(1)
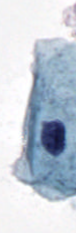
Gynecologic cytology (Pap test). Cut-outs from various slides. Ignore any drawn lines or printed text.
Interpretation: intermediate squamous cell(s).
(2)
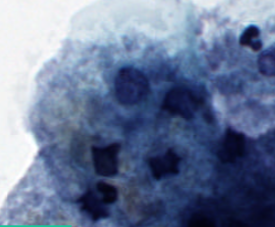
This shows shift in flora suggestive of bacterial vaginosis.
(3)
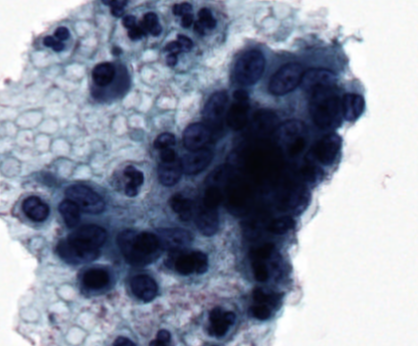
Endometrial cells with repair.
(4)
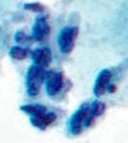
This shows neutrophil(s).
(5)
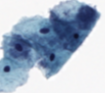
This shows shift in flora suggestive of bacterial vaginosis.